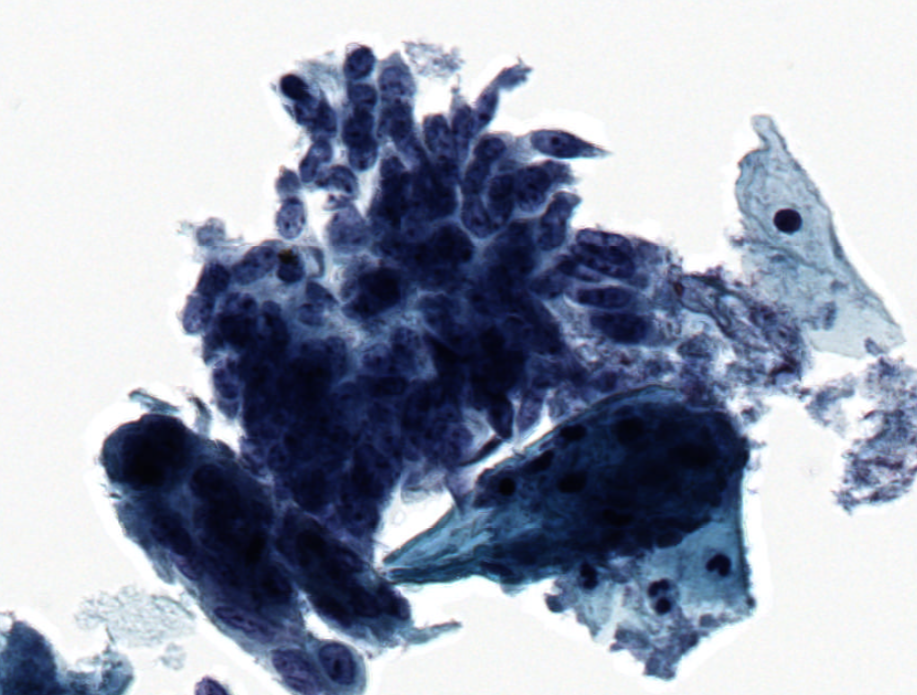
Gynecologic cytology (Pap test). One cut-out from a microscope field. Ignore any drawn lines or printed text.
Atypical endocervical cells, favor neoplastic.